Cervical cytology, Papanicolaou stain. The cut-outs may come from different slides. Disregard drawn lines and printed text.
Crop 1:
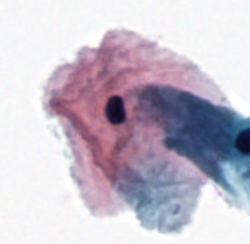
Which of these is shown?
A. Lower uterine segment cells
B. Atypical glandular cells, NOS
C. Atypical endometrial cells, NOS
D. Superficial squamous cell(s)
D. Superficial squamous cell(s)
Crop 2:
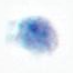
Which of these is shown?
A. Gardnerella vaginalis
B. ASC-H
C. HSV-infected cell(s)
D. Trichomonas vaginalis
D. Trichomonas vaginalis
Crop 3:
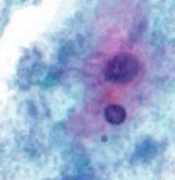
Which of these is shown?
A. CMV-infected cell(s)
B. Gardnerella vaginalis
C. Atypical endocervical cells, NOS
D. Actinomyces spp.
B. Gardnerella vaginalis